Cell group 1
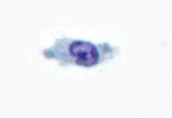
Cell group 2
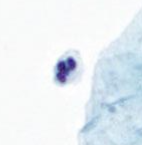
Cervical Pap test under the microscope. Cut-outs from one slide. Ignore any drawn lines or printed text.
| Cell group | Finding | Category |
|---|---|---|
| 1 | histiocyte(s) | - |
| 2 | neutrophil(s) | - |